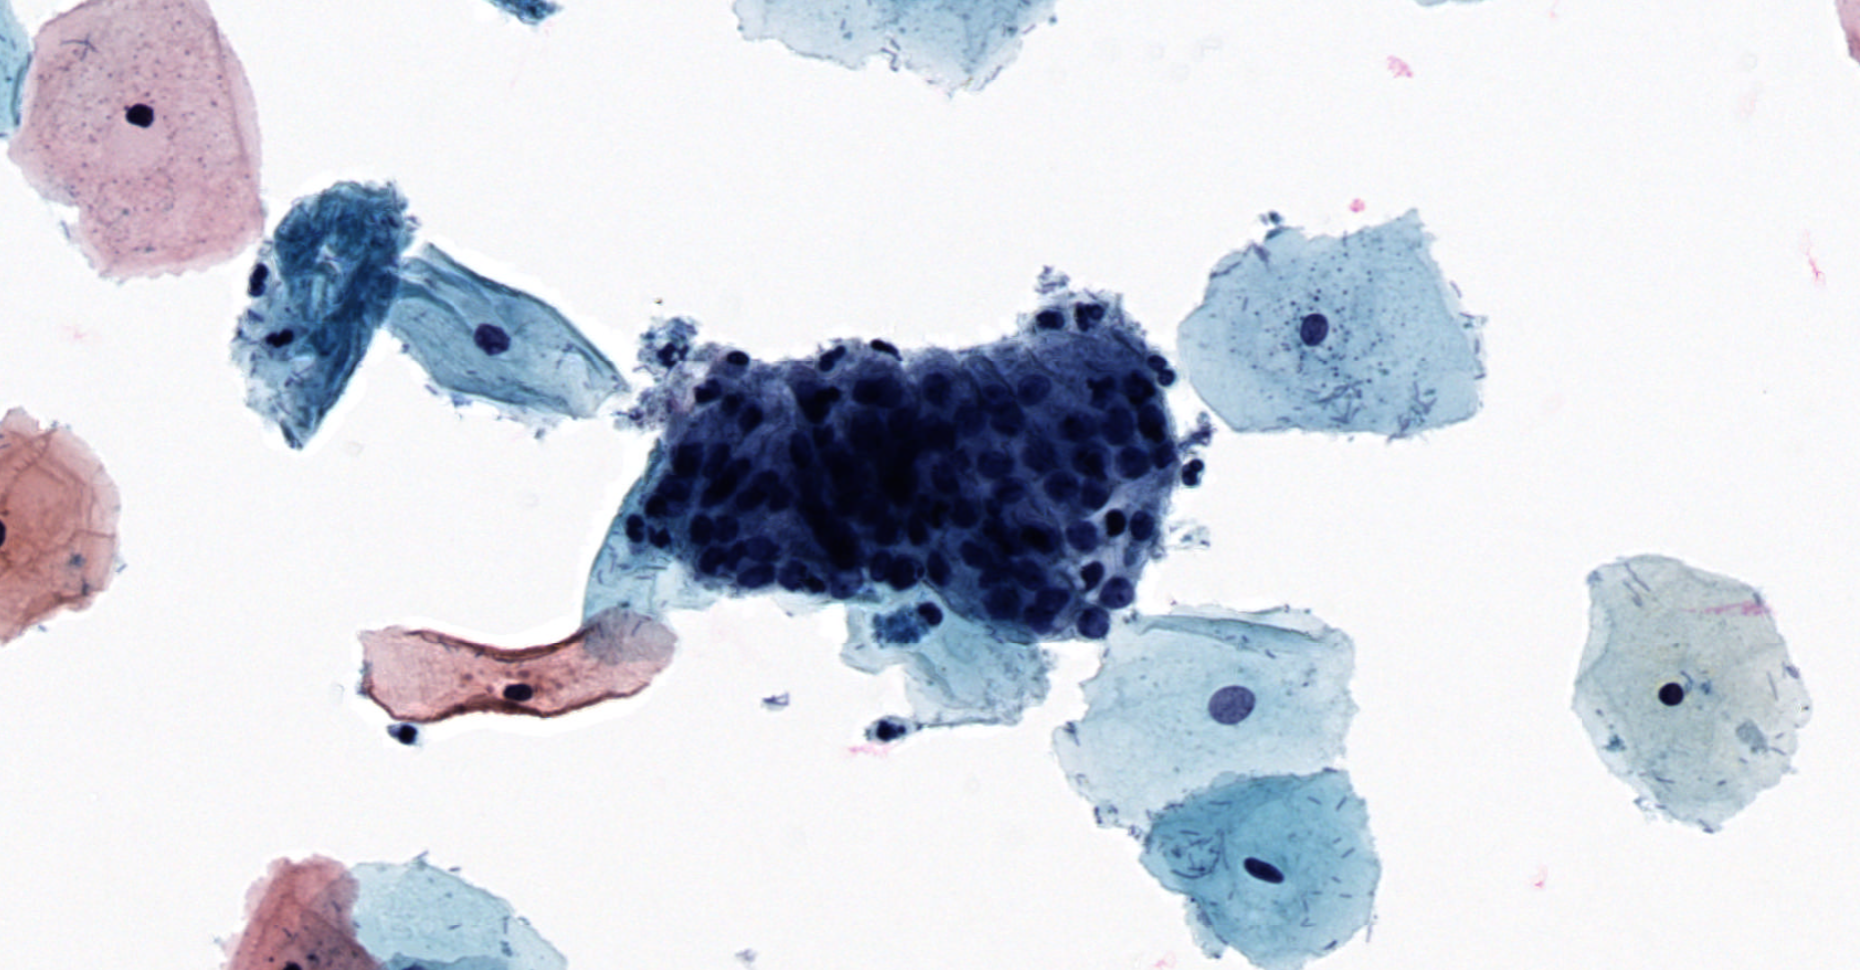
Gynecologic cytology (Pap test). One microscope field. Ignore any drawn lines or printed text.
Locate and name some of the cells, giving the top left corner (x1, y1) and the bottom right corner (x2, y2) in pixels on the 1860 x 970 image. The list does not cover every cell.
1. Superficial squamous cell(s): x1=11, y1=16, x2=385, y2=436
2. Superficial squamous cell(s): x1=328, y1=563, x2=610, y2=799
3. Intermediate squamous cell(s): x1=400, y1=204, x2=605, y2=455
4. Endocervical glandular cell(s): x1=610, y1=296, x2=1193, y2=648
5. Intermediate squamous cell(s): x1=1049, y1=646, x2=1390, y2=862
6. Superficial squamous cell(s): x1=1204, y1=206, x2=1545, y2=480
7. Superficial squamous cell(s): x1=1571, y1=539, x2=1860, y2=842